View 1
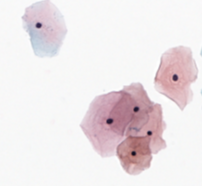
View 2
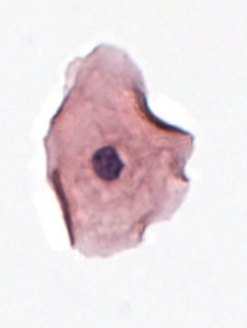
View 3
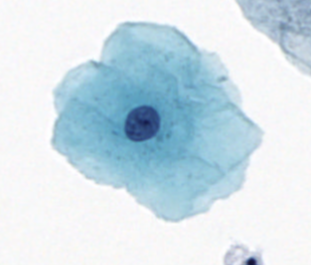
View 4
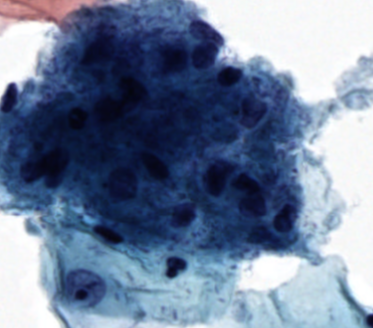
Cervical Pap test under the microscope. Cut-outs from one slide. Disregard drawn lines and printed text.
View 1: superficial squamous cell(s)
View 2: superficial squamous cell(s)
View 3: intermediate squamous cell(s)
View 4: atypical squamous cells of undetermined significance (ASC-US)